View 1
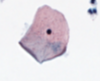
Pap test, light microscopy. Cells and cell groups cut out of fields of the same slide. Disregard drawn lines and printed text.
Seen here: superficial squamous cell(s) (category: normal cellular component).
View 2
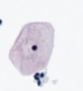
Read as superficial squamous cell(s).
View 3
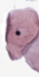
Superficial squamous cell(s). Category: normal cellular component.
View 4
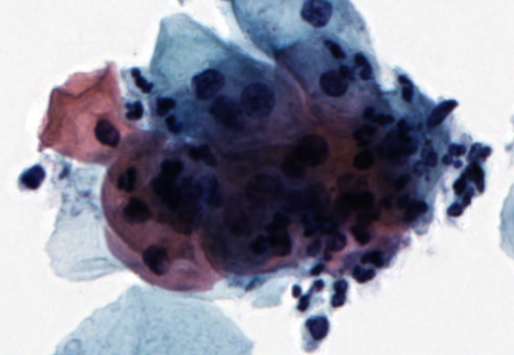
Interpretation: polymorphonuclear neutrophil(s).
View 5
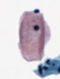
Seen here: superficial squamous cell(s) (category: normal cellular component).
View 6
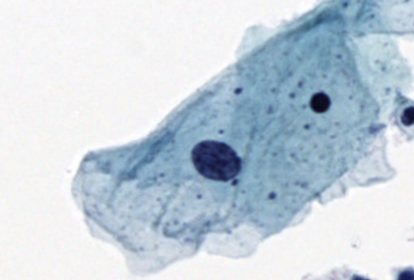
This shows intermediate squamous cell(s).